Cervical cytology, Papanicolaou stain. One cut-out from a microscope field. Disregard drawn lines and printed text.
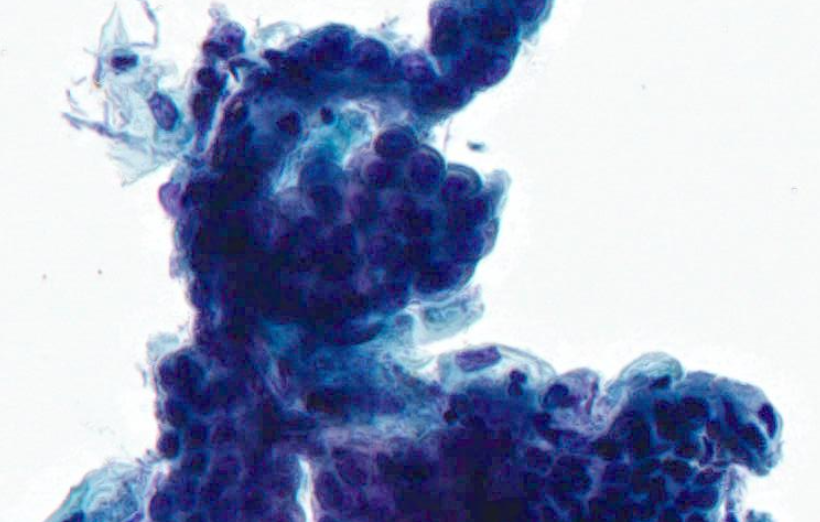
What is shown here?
Endocervical glandular cell(s). Category: normal cellular component.